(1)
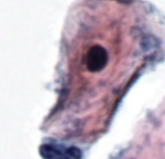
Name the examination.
Papanicolaou-stained cervical cytology.
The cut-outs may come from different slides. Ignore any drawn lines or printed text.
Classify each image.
Read as superficial squamous cell(s).
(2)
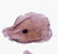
Interpretation: superficial squamous cell(s).
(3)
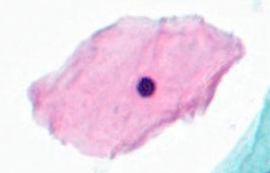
This shows superficial squamous cell(s).
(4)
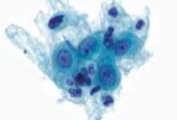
Seen here: squamous metaplasia (category: non-neoplastic finding).
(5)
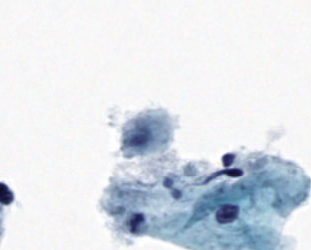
Interpretation: Trichomonas vaginalis.